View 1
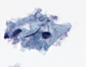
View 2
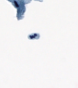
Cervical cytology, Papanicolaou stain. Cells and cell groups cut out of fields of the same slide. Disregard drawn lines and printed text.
View 1: Gardnerella vaginalis
View 2: polymorphonuclear neutrophil(s)